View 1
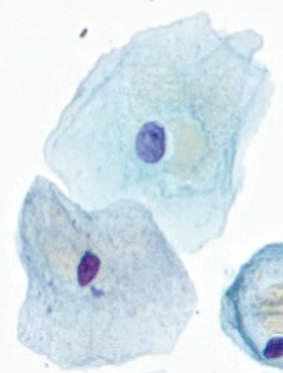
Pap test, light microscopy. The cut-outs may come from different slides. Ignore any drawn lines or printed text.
Interpretation: intermediate squamous cell(s).
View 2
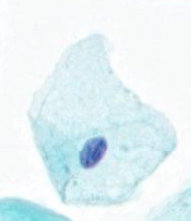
Seen here: intermediate squamous cell(s) (category: normal cellular component).
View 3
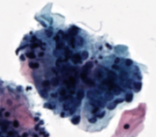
Endocervical cell(s). Category: normal cellular component.